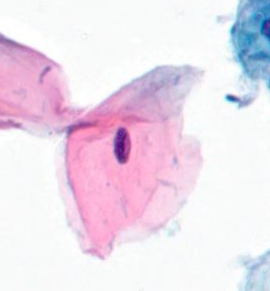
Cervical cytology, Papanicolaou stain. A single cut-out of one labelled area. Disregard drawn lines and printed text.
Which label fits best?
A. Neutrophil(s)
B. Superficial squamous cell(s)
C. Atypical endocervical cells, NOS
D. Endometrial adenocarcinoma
B. Superficial squamous cell(s)